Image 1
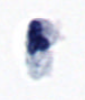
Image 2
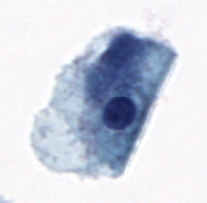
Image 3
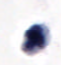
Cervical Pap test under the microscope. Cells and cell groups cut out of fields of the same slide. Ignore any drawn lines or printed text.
Image 1: polymorphonuclear neutrophil(s)
Image 2: Gardnerella vaginalis
Image 3: polymorphonuclear neutrophil(s)